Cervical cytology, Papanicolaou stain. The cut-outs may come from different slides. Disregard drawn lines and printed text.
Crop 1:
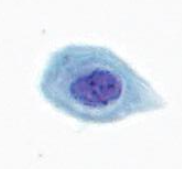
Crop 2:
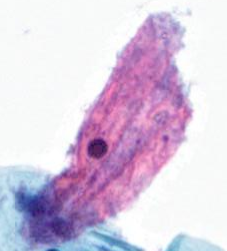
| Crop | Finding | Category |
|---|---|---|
| 1 | atypical squamous cells, cannot exclude HSIL (ASC-H) | epithelial cell abnormality, squamous |
| 2 | shift in flora suggestive of bacterial vaginosis | organism |